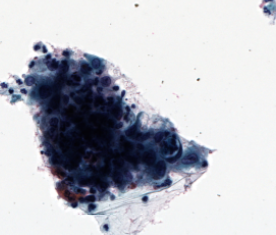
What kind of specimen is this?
Gynecologic cytology (Pap test).
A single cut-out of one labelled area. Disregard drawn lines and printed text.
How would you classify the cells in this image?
This shows ASC-H.